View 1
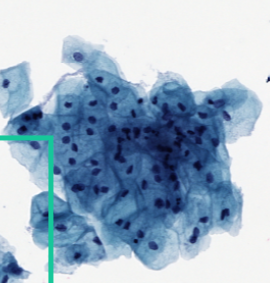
Pap test, light microscopy.
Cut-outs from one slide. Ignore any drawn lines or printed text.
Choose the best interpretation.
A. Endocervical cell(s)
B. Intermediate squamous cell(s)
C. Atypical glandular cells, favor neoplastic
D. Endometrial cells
B. Intermediate squamous cell(s)
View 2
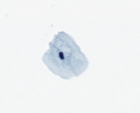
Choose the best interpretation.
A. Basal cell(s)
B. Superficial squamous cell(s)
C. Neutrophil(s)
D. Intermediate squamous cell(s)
B. Superficial squamous cell(s)
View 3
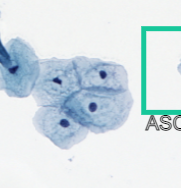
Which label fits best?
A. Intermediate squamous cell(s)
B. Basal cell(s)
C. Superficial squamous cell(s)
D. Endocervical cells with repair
A. Intermediate squamous cell(s)